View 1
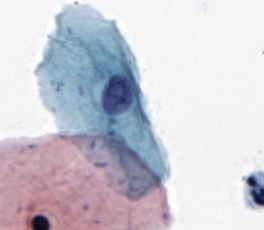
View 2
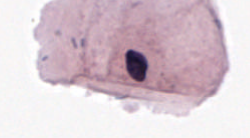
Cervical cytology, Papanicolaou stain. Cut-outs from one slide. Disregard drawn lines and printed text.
View 1: intermediate squamous cell(s)
View 2: superficial squamous cell(s)